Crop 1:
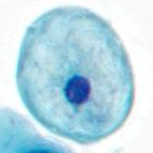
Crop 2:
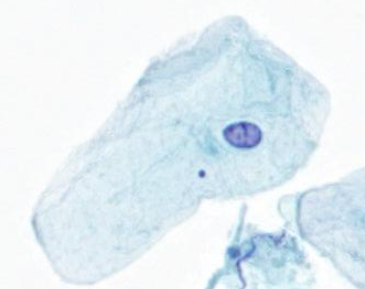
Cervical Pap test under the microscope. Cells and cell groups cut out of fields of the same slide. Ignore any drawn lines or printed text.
{"crop_1": "intermediate squamous cell(s)", "crop_2": "intermediate squamous cell(s)"}